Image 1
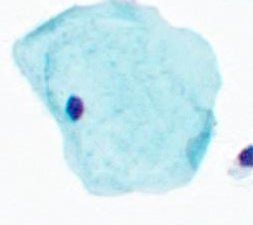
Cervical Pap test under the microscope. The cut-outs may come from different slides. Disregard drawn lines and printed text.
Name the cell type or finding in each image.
Read as superficial squamous cell(s).
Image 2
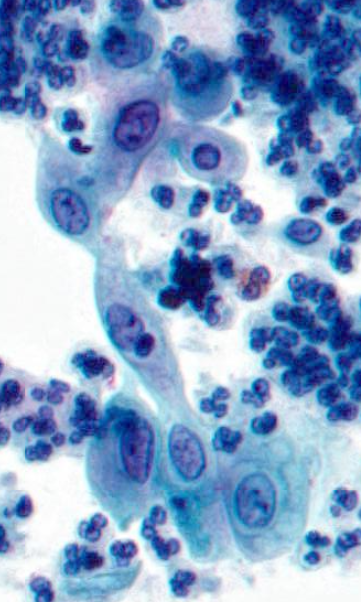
Squamous metaplasia. Category: non-neoplastic finding.
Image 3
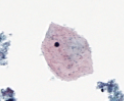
Superficial squamous cell(s). Category: normal cellular component.
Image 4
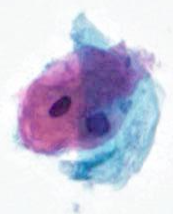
This shows superficial squamous cell(s).